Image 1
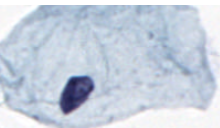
Pap test, light microscopy.
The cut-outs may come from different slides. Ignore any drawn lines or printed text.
Intermediate squamous cell(s).
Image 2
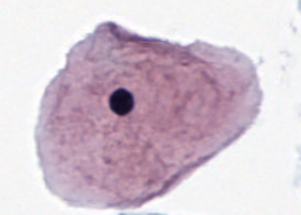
Interpretation: superficial squamous cell(s).
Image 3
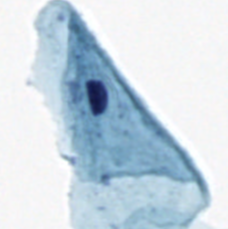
Superficial squamous cell(s). Category: normal cellular component.
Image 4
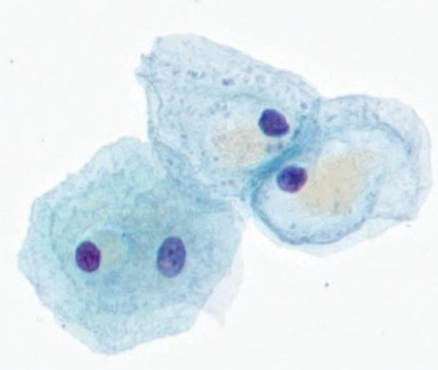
Intermediate squamous cell(s).
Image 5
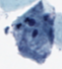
Interpretation: Gardnerella vaginalis.
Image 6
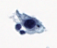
LSIL.